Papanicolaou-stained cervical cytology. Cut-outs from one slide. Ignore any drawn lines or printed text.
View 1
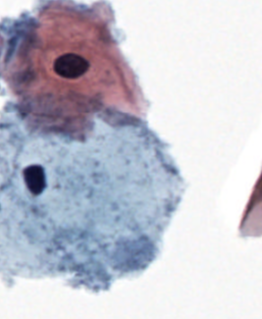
Interpretation: Gardnerella vaginalis (shift in flora suggestive of bacterial vaginosis).
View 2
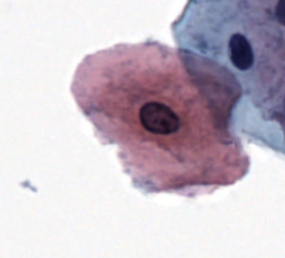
This shows superficial squamous cell(s).
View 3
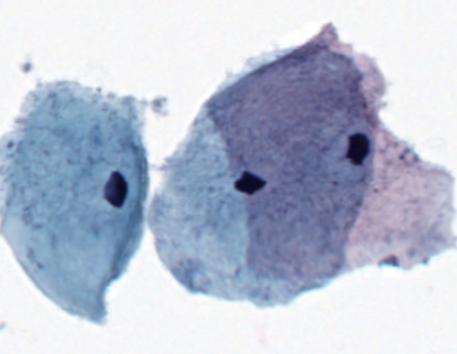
This shows superficial squamous cell(s).